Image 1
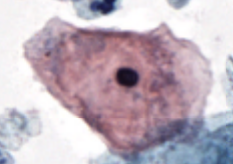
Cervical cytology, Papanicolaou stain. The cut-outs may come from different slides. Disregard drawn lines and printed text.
This shows superficial squamous cell(s).
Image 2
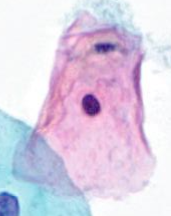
Superficial squamous cell(s). Category: normal cellular component.
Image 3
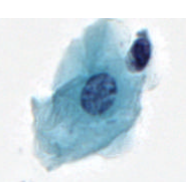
Intermediate squamous cell(s). Category: normal cellular component.
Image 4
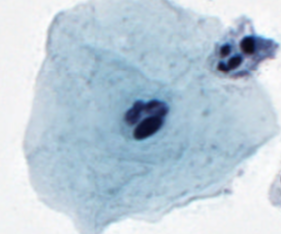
Read as superficial squamous cell(s).
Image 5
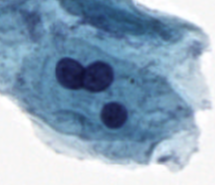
Seen here: superficial squamous cell(s) (category: normal cellular component).
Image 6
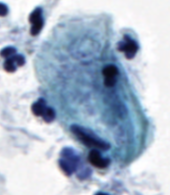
Read as superficial squamous cell(s).